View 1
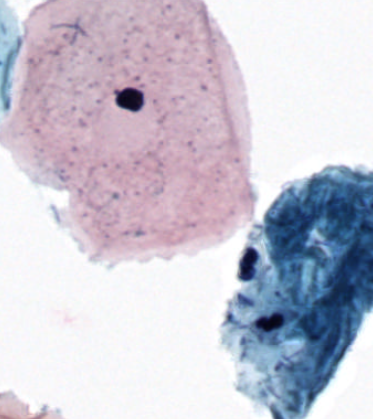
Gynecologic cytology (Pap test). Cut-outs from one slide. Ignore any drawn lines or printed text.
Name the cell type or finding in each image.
Interpretation: superficial squamous cell(s).
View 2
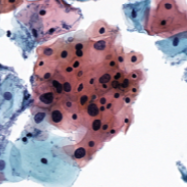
This shows low-grade squamous intraepithelial lesion (LSIL).
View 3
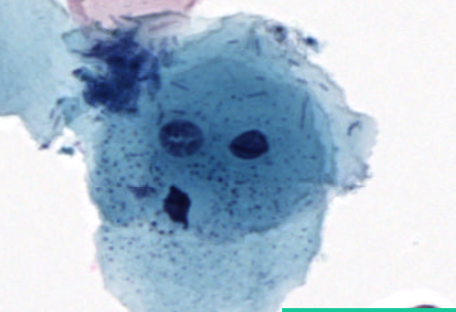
This shows intermediate squamous cell(s).
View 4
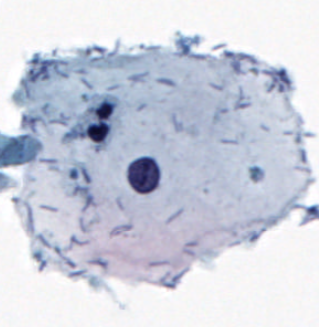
Seen here: intermediate squamous cell(s) (category: normal cellular component).
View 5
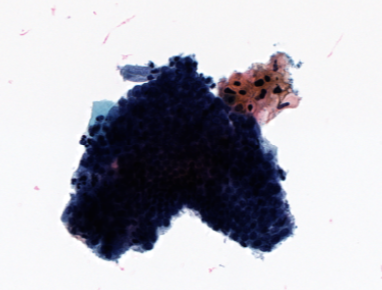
This shows endocervical glandular cell(s).
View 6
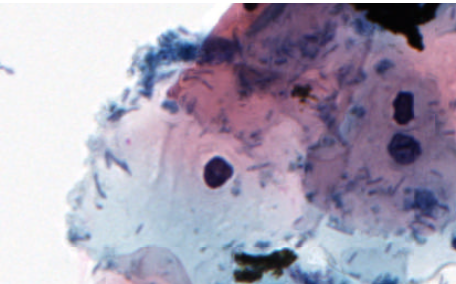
This shows superficial squamous cell(s).
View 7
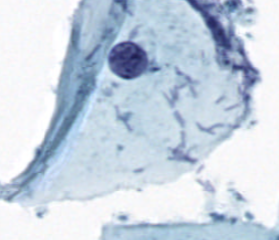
Intermediate squamous cell(s). Category: normal cellular component.
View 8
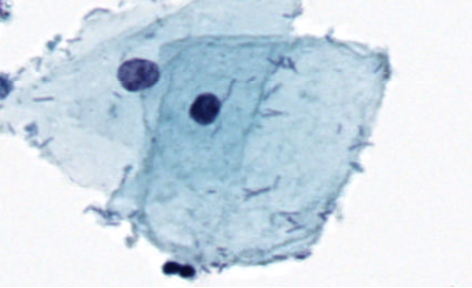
Interpretation: intermediate squamous cell(s).